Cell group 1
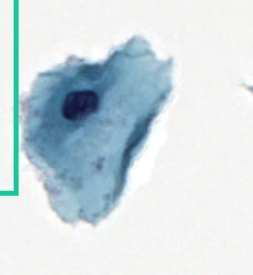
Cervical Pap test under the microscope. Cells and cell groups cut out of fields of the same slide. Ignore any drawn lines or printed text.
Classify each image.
Read as intermediate squamous cell(s).
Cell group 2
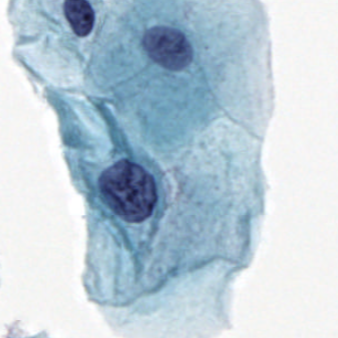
Intermediate squamous cell(s). Category: normal cellular component.
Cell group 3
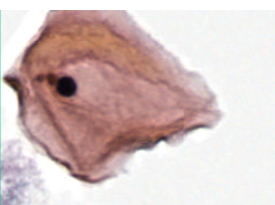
Superficial squamous cell(s). Category: normal cellular component.
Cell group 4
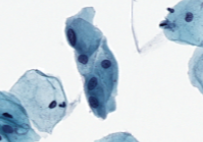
Interpretation: squamous metaplasia.
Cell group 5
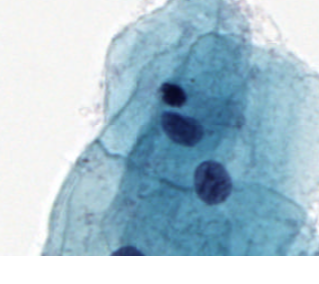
Interpretation: intermediate squamous cell(s).